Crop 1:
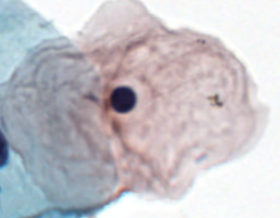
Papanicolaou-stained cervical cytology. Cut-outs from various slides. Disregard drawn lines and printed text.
Read as superficial squamous cell(s).
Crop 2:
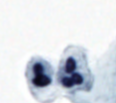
Interpretation: polymorphonuclear neutrophil(s).
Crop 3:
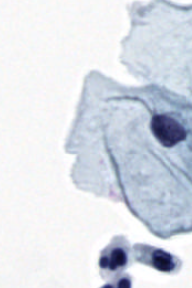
Intermediate squamous cell(s). Category: normal cellular component.
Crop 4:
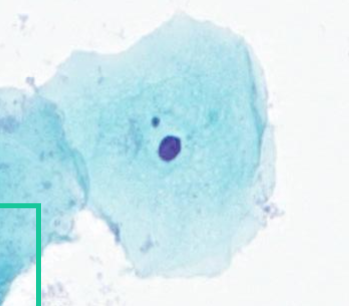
Superficial squamous cell(s).
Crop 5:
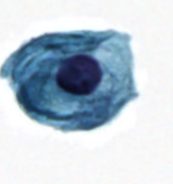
This shows atypical squamous cells of undetermined significance (ASC-US).